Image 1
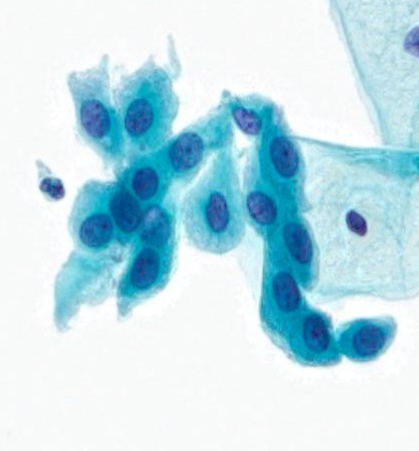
Papanicolaou-stained cervical cytology.
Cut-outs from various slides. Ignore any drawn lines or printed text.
{"finding": "squamous metaplasia", "category": "non-neoplastic finding"}
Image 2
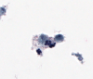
{"finding": "Trichomonas vaginalis", "category": "organism"}
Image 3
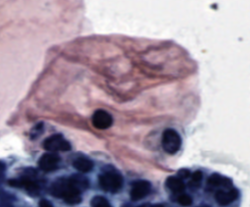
{"finding": "superficial squamous cell(s)", "category": "normal cellular component"}